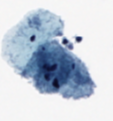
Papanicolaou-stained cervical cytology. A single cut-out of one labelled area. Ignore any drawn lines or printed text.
Finding: Gardnerella vaginalis
Category: organism